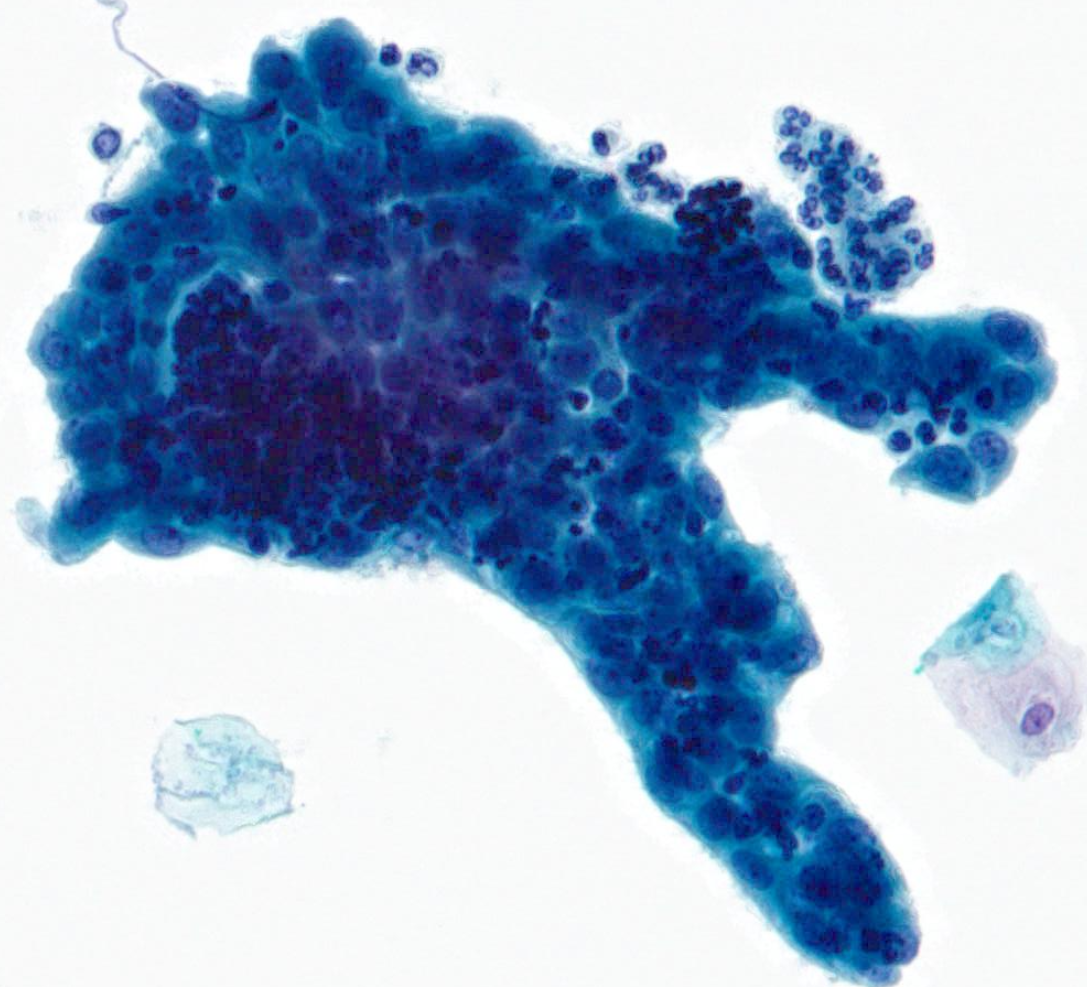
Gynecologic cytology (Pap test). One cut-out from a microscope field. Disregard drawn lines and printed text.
{"finding": "squamous metaplasia", "category": "non-neoplastic finding"}